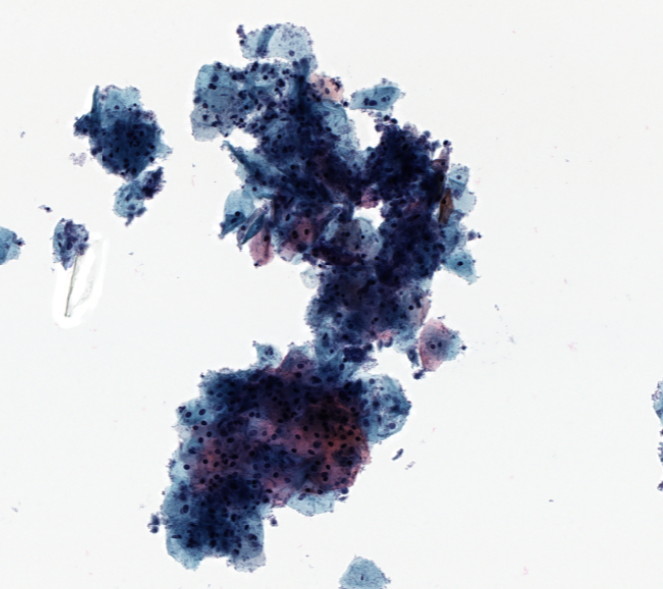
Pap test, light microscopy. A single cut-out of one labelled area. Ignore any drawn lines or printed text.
Read as Gardnerella vaginalis (shift in flora suggestive of bacterial vaginosis).